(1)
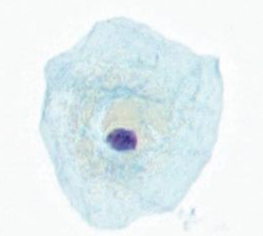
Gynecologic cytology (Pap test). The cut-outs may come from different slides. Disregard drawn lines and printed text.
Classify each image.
Superficial squamous cell(s). Category: normal cellular component.
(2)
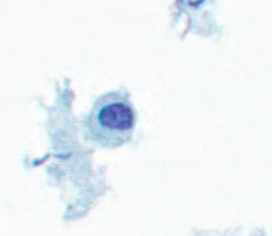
Basal cell(s). Category: normal cellular component.
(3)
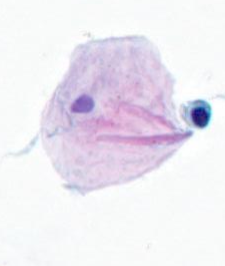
This shows superficial squamous cell(s).